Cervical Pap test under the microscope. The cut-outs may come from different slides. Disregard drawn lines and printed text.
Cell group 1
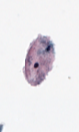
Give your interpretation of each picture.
The finding here is superficial squamous cell(s).
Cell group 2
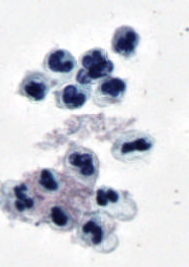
The finding here is neutrophil(s).
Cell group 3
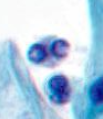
Read as neutrophil(s).
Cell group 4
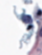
Seen here: endocervical glandular cell(s) (category: normal cellular component).
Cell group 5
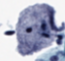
Gardnerella vaginalis.
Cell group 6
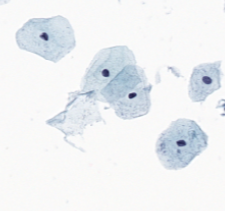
This shows intermediate squamous cell(s).